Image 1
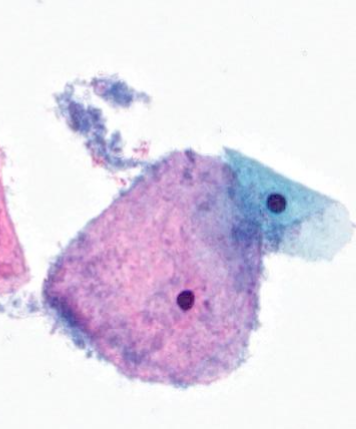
Gynecologic cytology (Pap test).
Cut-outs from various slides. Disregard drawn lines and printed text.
Finding: shift in flora suggestive of bacterial vaginosis
Category: organism
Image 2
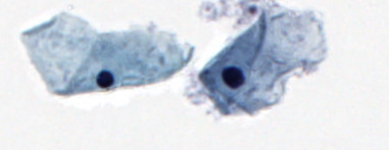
Finding: intermediate squamous cell(s)
Category: normal cellular component
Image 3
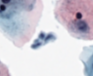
Finding: Trichomonas vaginalis
Category: organism
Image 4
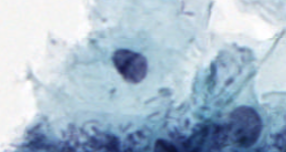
Finding: intermediate squamous cell(s)
Category: normal cellular component
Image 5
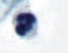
Finding: polymorphonuclear neutrophil(s)
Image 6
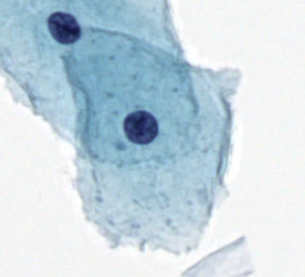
Finding: intermediate squamous cell(s)
Category: normal cellular component